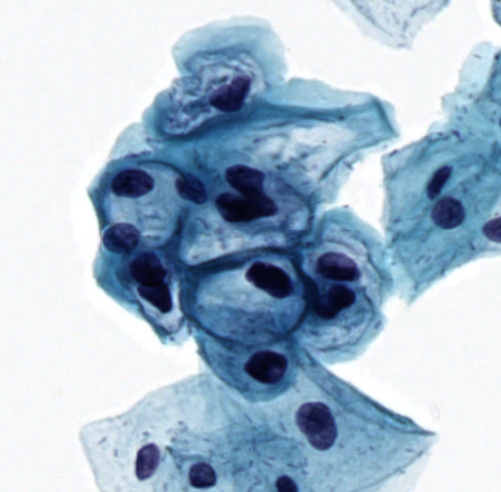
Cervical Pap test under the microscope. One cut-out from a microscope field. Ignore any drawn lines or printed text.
Read as low-grade squamous intraepithelial lesion (LSIL).